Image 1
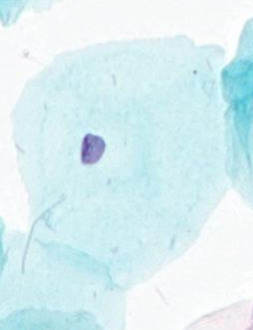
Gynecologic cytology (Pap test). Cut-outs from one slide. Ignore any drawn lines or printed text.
This shows intermediate squamous cell(s).
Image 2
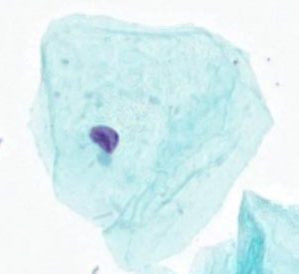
The finding here is intermediate squamous cell(s).
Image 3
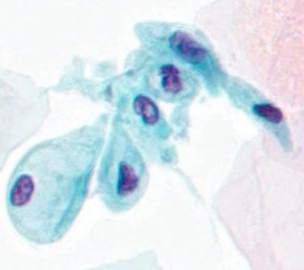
Read as squamous metaplasia.
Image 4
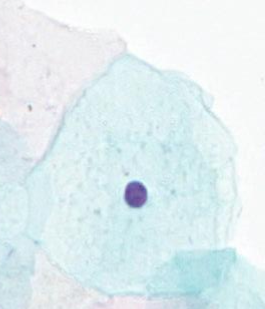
This shows superficial squamous cell(s).